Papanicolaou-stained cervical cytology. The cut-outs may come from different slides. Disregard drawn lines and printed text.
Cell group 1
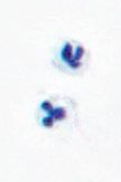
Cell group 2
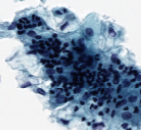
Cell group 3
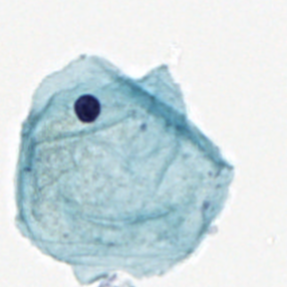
Cell group 1: polymorphonuclear neutrophil(s)
Cell group 2: polymorphonuclear neutrophil(s)
Cell group 3: superficial squamous cell(s)